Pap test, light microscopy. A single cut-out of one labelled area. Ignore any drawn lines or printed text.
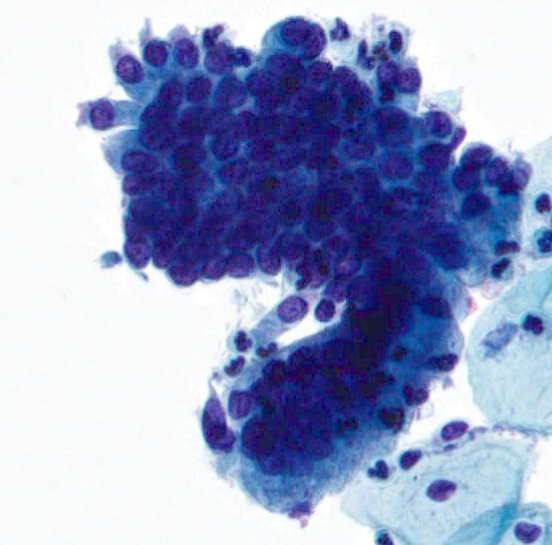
The finding here is endocervical glandular cell(s).